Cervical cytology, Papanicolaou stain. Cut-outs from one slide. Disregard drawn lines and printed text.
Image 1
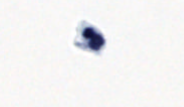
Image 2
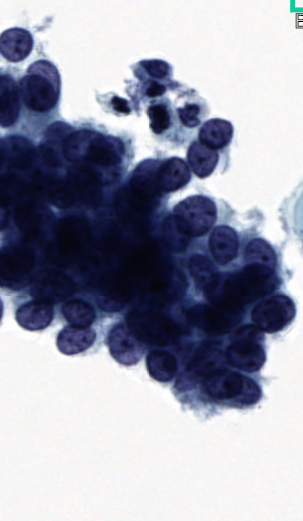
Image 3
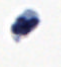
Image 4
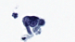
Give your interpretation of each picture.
Image 1: neutrophil(s)
Image 2: atypical squamous cells, cannot exclude HSIL (ASC-H)
Image 3: neutrophil(s)
Image 4: HSIL